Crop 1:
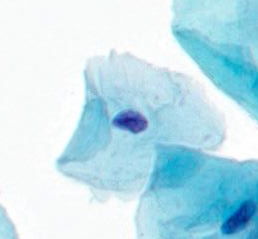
Cervical Pap test under the microscope.
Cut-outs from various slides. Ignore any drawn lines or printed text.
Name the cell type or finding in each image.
Interpretation: intermediate squamous cell(s).
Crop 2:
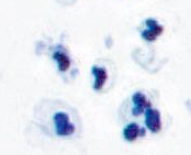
Interpretation: neutrophil(s).
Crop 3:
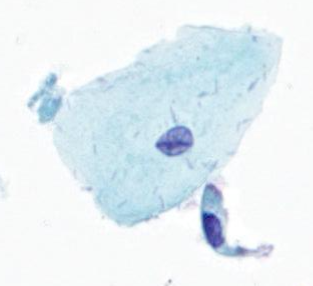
Intermediate squamous cell(s).
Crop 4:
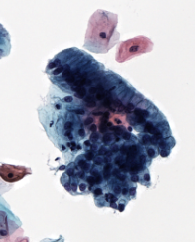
The finding here is endocervical cell(s).
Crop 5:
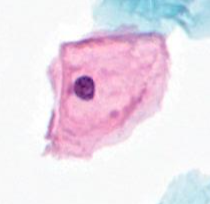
Interpretation: superficial squamous cell(s).